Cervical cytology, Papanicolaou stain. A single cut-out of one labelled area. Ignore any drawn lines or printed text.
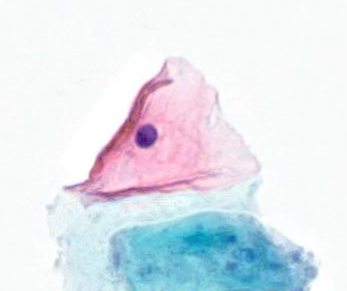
Finding: superficial squamous cell(s)
Category: normal cellular component